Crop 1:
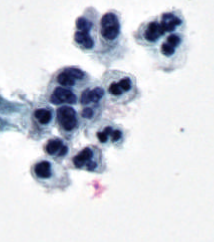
Papanicolaou-stained cervical cytology.
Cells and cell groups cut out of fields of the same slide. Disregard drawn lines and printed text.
Finding: neutrophil(s)
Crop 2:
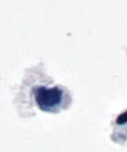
Finding: neutrophil(s)
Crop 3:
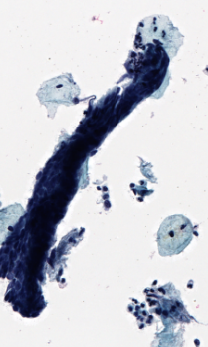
Finding: atypical glandular cells, not otherwise specified (AGC-NOS)
Category: epithelial cell abnormality, glandular
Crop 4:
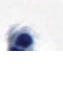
Finding: neutrophil(s)
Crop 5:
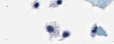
Finding: neutrophil(s)
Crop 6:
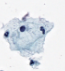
Finding: intermediate squamous cell(s)
Category: normal cellular component